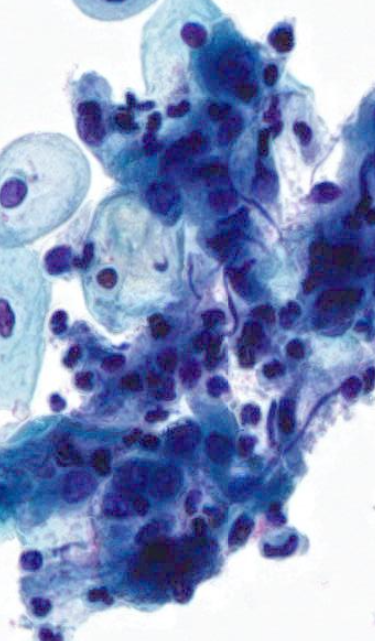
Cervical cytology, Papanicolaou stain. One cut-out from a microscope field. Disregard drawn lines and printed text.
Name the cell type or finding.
This shows endocervical glandular cell(s).